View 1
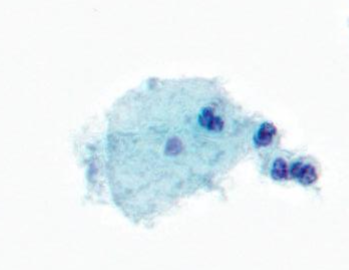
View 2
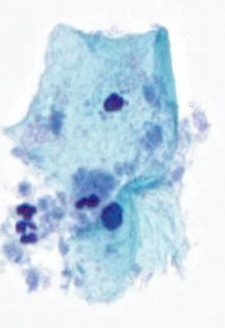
Papanicolaou-stained cervical cytology.
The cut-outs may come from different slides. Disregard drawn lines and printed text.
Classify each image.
View 1: Gardnerella vaginalis
View 2: intermediate squamous cell(s)